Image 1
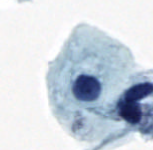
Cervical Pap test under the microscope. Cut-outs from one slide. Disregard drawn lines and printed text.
This shows intermediate squamous cell(s).
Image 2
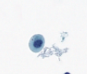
Interpretation: parabasal cell(s).
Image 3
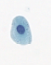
The finding here is parabasal cell(s).
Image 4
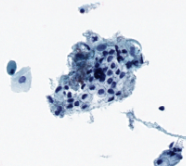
The finding here is endocervical cell(s).